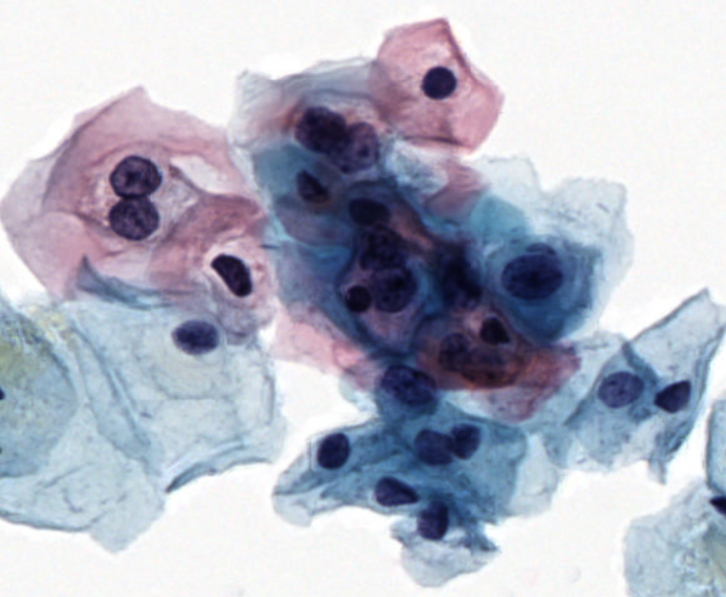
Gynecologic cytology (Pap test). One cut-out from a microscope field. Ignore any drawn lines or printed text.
Interpretation: LSIL.